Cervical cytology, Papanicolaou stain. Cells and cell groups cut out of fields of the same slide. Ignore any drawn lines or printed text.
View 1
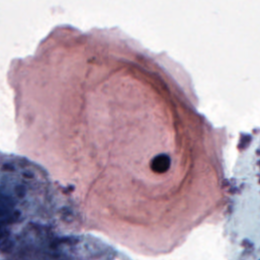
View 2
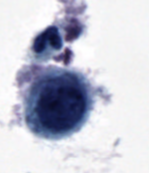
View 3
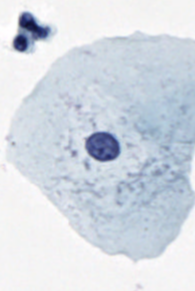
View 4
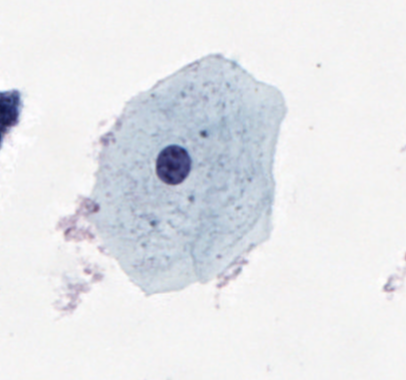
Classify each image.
View 1: superficial squamous cell(s)
View 2: atypical squamous cells, cannot exclude HSIL (ASC-H)
View 3: intermediate squamous cell(s)
View 4: intermediate squamous cell(s)